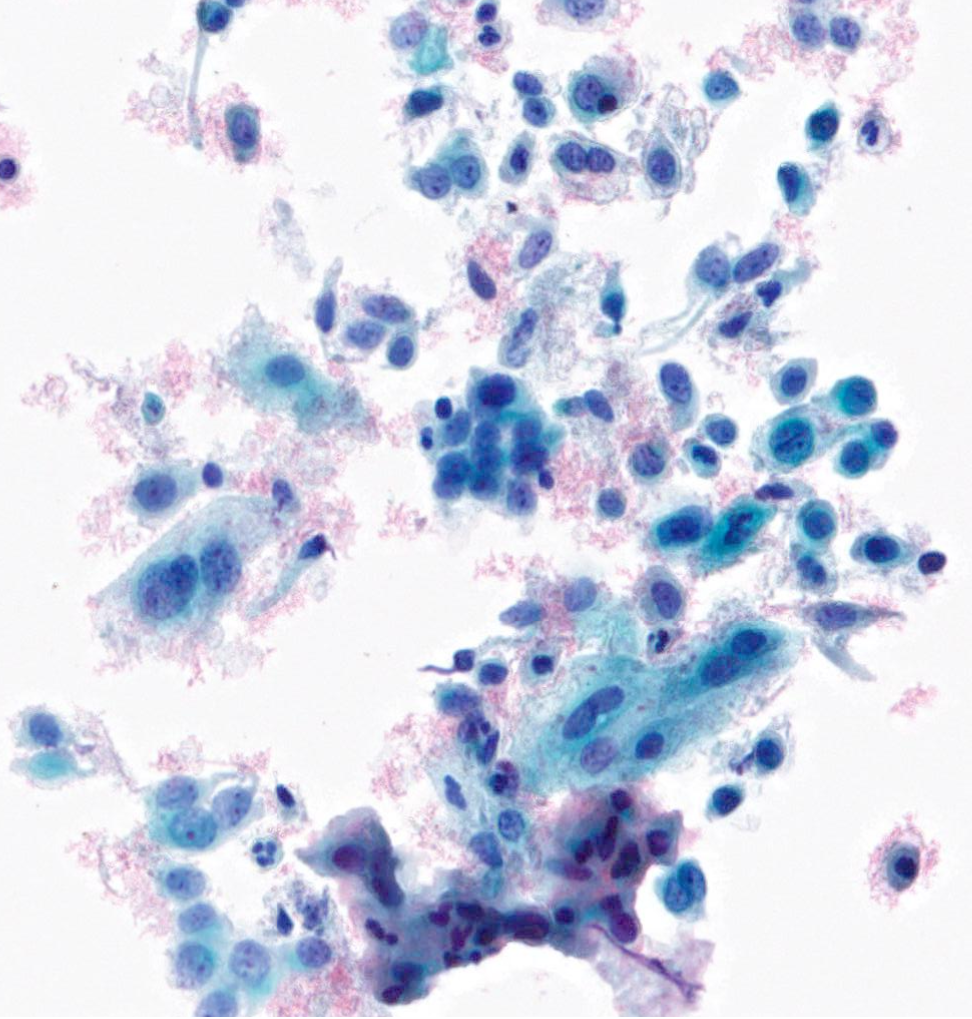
Cervical Pap test under the microscope.
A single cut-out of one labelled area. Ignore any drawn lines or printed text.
{"finding": "squamous cell carcinoma", "category": "epithelial cell abnormality, squamous"}